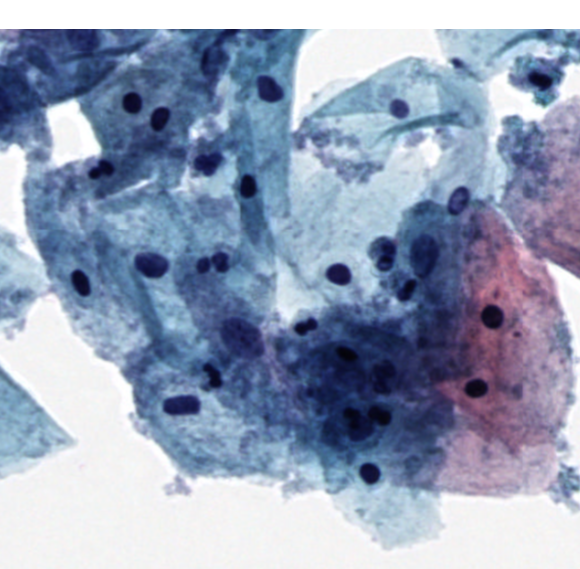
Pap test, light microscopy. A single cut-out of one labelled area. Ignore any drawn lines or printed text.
Finding: atypical squamous cells of undetermined significance (ASC-US)
Category: epithelial cell abnormality, squamous